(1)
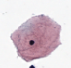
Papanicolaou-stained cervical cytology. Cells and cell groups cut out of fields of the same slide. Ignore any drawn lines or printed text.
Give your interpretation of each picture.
This shows superficial squamous cell(s).
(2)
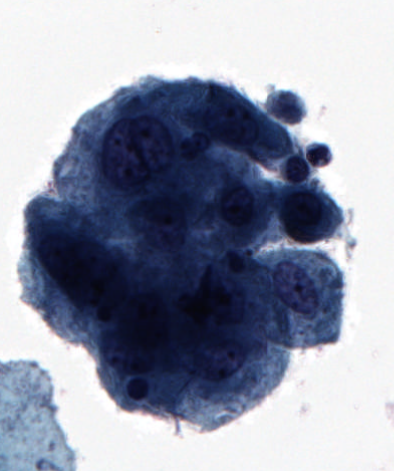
Atypical squamous cells, cannot exclude HSIL (ASC-H). Category: epithelial cell abnormality, squamous.
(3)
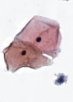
Read as superficial squamous cell(s).
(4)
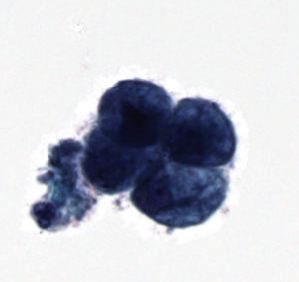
Seen here: endocervical cell(s) (category: normal cellular component).
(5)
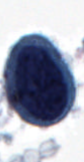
Atypical squamous cells, cannot exclude HSIL (ASC-H). Category: epithelial cell abnormality, squamous.
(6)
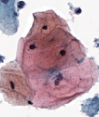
The finding here is superficial squamous cell(s).